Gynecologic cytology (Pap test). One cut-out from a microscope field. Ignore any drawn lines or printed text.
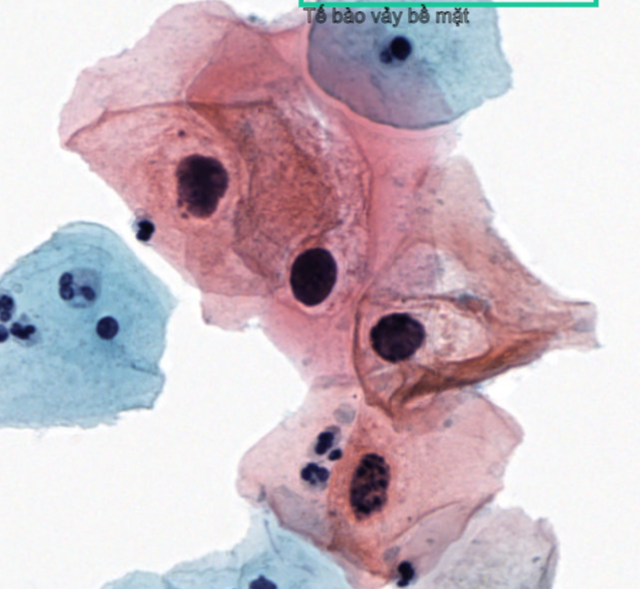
LSIL. Category: epithelial cell abnormality, squamous.